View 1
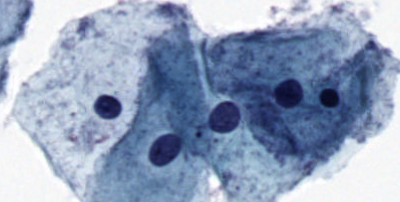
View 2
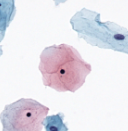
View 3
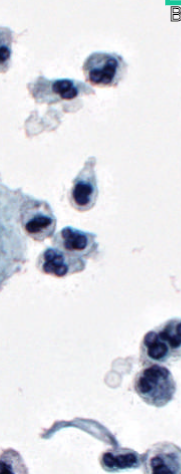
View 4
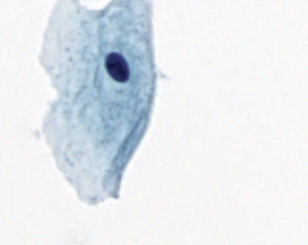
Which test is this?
Cervical cytology, Papanicolaou stain.
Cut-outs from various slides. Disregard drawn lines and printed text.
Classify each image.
View 1: Gardnerella vaginalis (shift in flora suggestive of bacterial vaginosis)
View 2: superficial squamous cell(s)
View 3: polymorphonuclear neutrophil(s)
View 4: superficial squamous cell(s)